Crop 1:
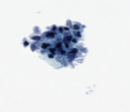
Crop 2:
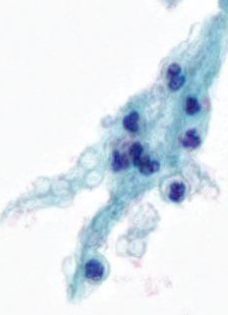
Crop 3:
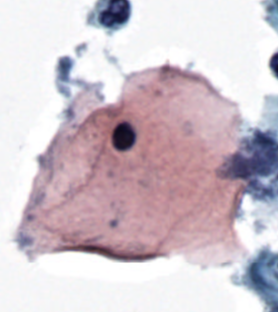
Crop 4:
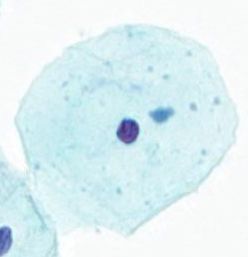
Pap test, light microscopy.
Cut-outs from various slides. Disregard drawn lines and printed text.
Crop 1: neutrophil(s)
Crop 2: neutrophil(s)
Crop 3: superficial squamous cell(s)
Crop 4: superficial squamous cell(s)